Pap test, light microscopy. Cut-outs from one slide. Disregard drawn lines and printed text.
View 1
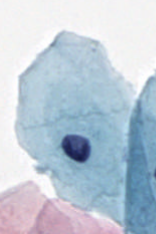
This shows intermediate squamous cell(s).
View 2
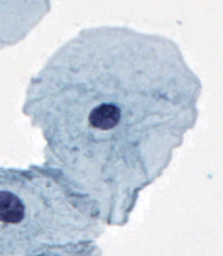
Interpretation: intermediate squamous cell(s).
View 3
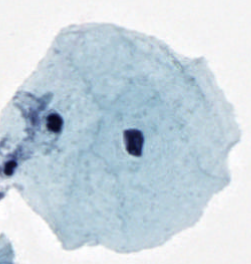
The finding here is intermediate squamous cell(s).
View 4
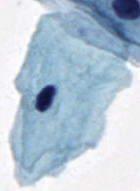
Read as intermediate squamous cell(s).